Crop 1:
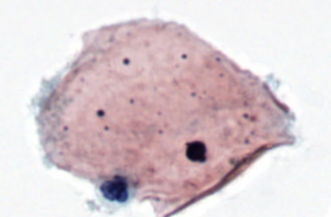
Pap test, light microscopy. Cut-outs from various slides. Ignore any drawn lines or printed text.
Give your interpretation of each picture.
Seen here: superficial squamous cell(s) (category: normal cellular component).
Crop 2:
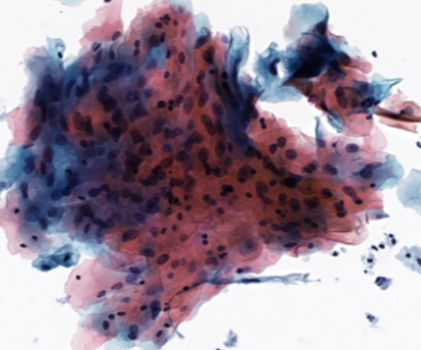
Interpretation: LSIL.
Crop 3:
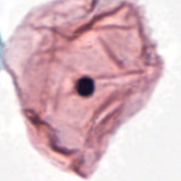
Seen here: superficial squamous cell(s) (category: normal cellular component).
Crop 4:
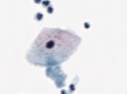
Read as superficial squamous cell(s).
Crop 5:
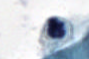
Read as polymorphonuclear neutrophil(s).
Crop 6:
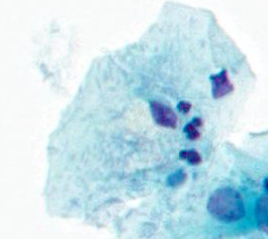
Intermediate squamous cell(s).
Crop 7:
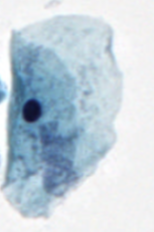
Interpretation: superficial squamous cell(s).
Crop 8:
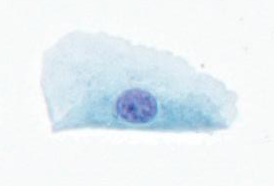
Read as intermediate squamous cell(s).